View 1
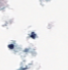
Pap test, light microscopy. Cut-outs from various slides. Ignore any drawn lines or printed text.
Read as neutrophil(s).
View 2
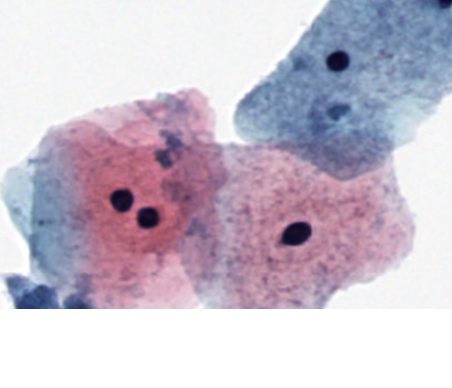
The finding here is shift in flora suggestive of bacterial vaginosis.
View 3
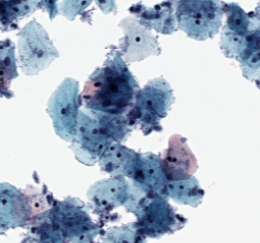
Read as shift in flora suggestive of bacterial vaginosis.
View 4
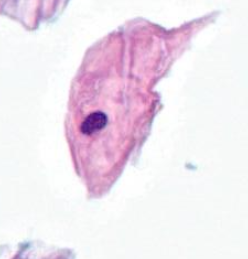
This shows superficial squamous cell(s).
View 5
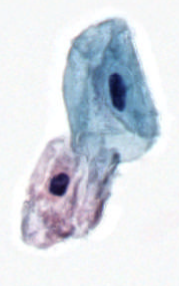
The finding here is intermediate squamous cell(s).
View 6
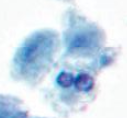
The finding here is Trichomonas vaginalis.